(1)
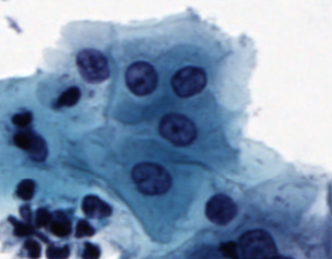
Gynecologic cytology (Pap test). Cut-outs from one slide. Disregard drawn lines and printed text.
Finding: intermediate squamous cell(s)
Category: normal cellular component
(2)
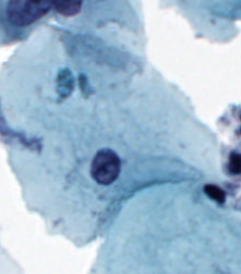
Finding: intermediate squamous cell(s)
Category: normal cellular component